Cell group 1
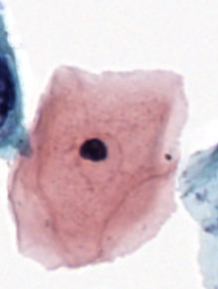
Papanicolaou-stained cervical cytology.
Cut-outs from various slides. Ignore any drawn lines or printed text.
Finding: superficial squamous cell(s)
Category: normal cellular component
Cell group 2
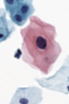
Finding: LSIL
Category: epithelial cell abnormality, squamous
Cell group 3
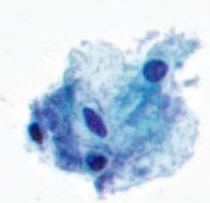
Finding: Gardnerella vaginalis
Category: organism
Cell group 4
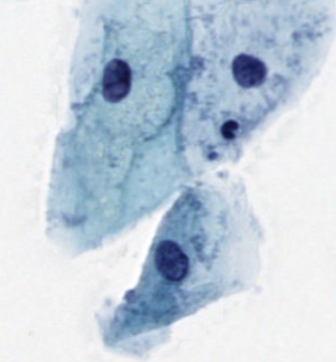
Finding: intermediate squamous cell(s)
Category: normal cellular component